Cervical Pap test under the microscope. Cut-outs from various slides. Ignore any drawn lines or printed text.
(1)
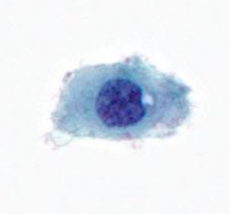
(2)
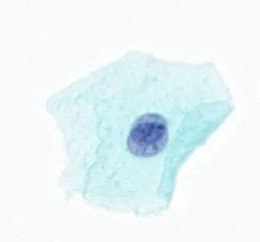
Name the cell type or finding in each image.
Image 1: ASC-H
Image 2: intermediate squamous cell(s)